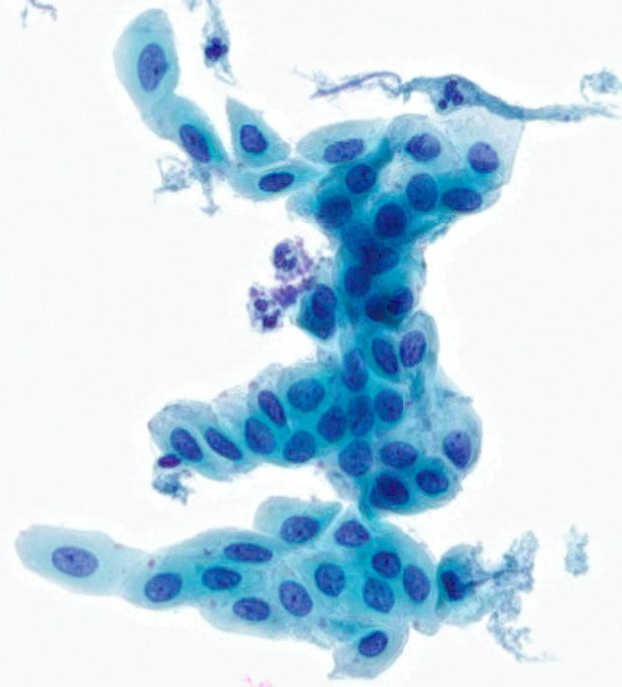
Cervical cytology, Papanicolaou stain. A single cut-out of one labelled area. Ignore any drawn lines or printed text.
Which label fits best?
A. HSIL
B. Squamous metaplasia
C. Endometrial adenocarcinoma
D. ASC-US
B. Squamous metaplasia